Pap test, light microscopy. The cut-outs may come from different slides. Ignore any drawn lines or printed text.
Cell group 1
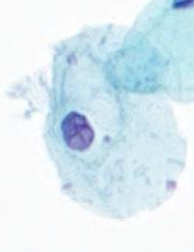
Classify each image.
The finding here is LSIL.
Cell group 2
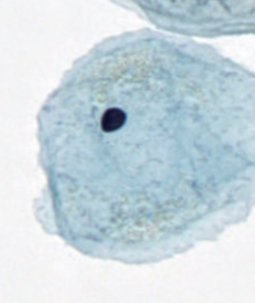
Read as superficial squamous cell(s).
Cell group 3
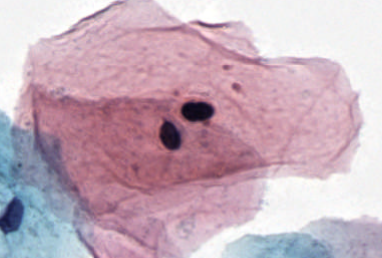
Superficial squamous cell(s).
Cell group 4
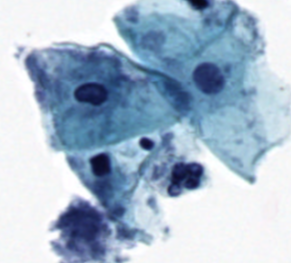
Seen here: shift in flora suggestive of bacterial vaginosis (category: organism).
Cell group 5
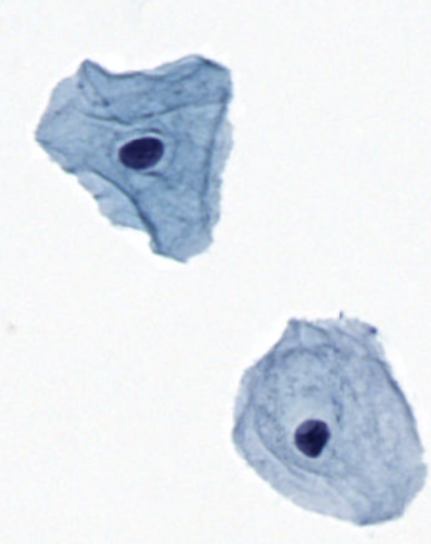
Read as intermediate squamous cell(s).